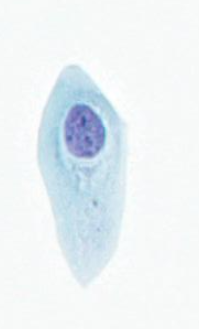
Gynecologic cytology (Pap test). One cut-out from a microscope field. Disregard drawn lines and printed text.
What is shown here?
The finding here is squamous metaplasia.